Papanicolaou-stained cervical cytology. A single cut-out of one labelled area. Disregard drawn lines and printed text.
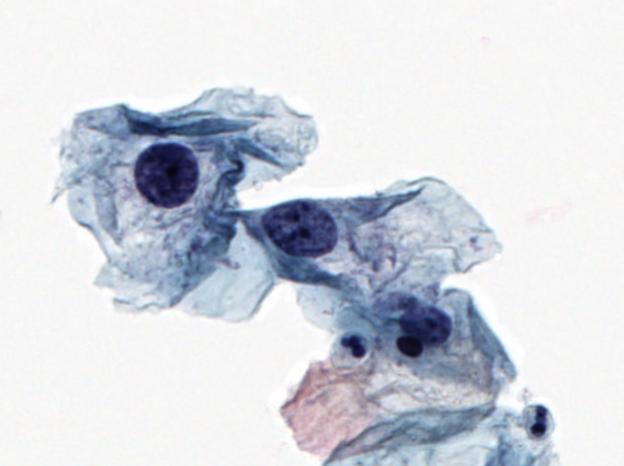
Read as LSIL.